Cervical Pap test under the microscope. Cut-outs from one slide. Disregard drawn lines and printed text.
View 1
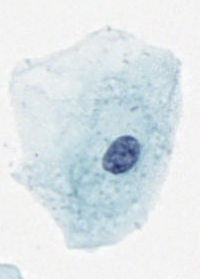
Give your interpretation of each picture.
Intermediate squamous cell(s).
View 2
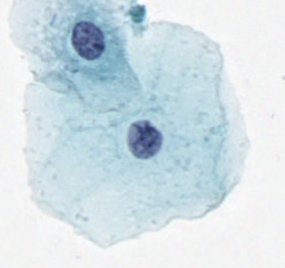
This shows intermediate squamous cell(s).
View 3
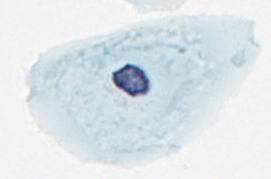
Intermediate squamous cell(s). Category: normal cellular component.
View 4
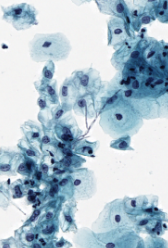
Interpretation: fungal organisms morphologically consistent with Candida spp.
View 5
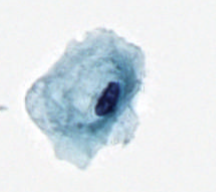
The finding here is intermediate squamous cell(s).